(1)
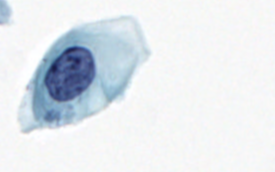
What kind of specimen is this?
Cervical cytology, Papanicolaou stain.
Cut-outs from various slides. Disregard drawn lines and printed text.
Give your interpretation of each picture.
ASC-US. Category: epithelial cell abnormality, squamous.
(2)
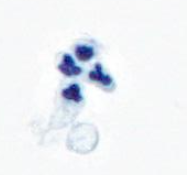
Interpretation: neutrophil(s).
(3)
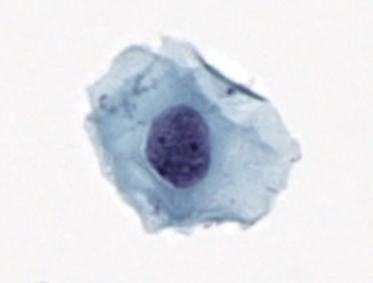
ASC-US. Category: epithelial cell abnormality, squamous.
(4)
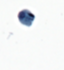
Endocervical cell(s).
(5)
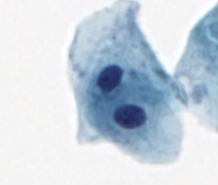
Intermediate squamous cell(s). Category: normal cellular component.